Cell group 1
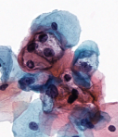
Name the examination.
Cervical Pap test under the microscope.
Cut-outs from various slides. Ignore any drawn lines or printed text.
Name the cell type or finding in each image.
Seen here: low-grade squamous intraepithelial lesion (LSIL) (category: epithelial cell abnormality, squamous).
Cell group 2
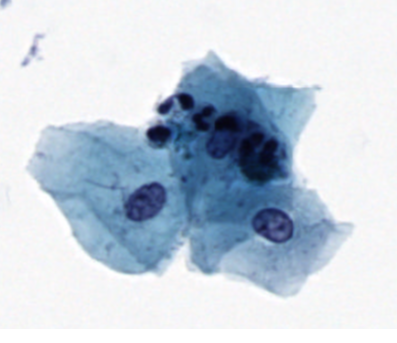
This shows intermediate squamous cell(s).
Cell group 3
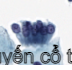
Interpretation: endocervical cell(s).
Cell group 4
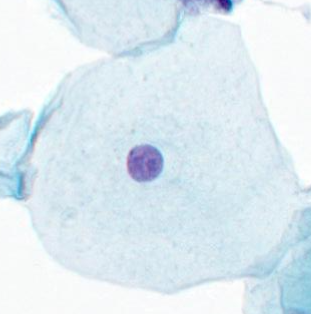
The finding here is intermediate squamous cell(s).
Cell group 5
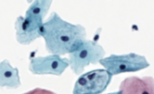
Interpretation: intermediate squamous cell(s).
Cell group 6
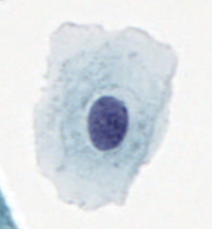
The finding here is intermediate squamous cell(s).
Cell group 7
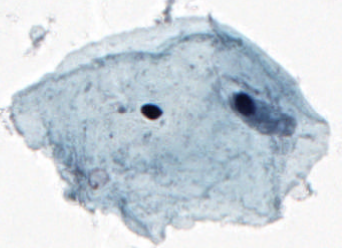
The finding here is superficial squamous cell(s).
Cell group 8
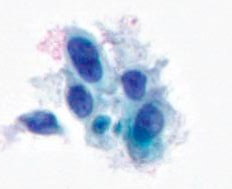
Seen here: HSIL (category: epithelial cell abnormality, squamous).